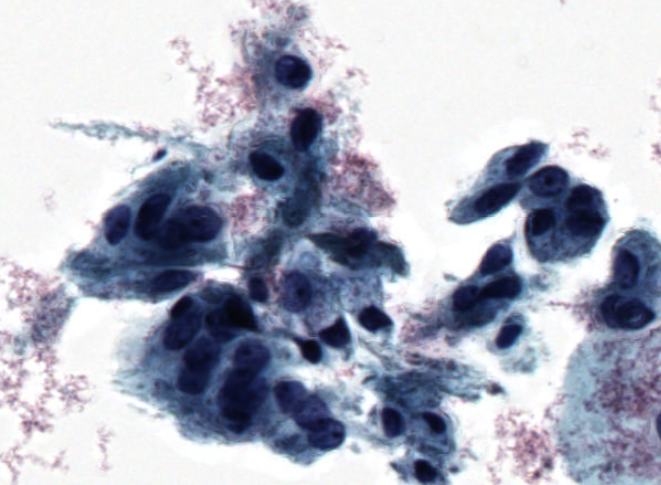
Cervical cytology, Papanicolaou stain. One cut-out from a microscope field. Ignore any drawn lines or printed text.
Interpretation: atypical endocervical cells, favor neoplastic.